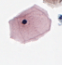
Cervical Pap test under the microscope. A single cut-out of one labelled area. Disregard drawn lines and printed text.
{"finding": "superficial squamous cell(s)", "category": "normal cellular component"}